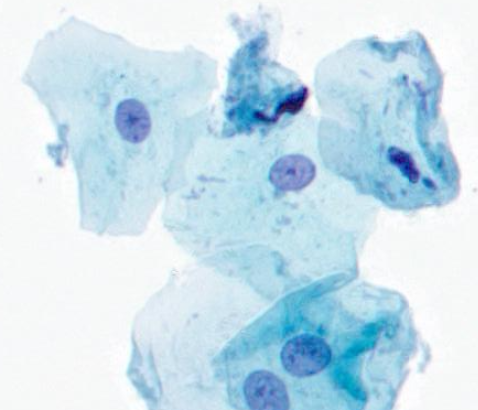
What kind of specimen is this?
Gynecologic cytology (Pap test).
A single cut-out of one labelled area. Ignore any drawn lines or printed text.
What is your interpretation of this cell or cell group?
Interpretation: intermediate squamous cell(s).